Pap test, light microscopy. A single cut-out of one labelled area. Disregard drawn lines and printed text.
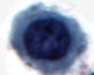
{"finding": "basal cell(s)", "category": "normal cellular component"}